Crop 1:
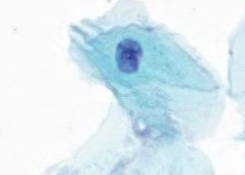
Papanicolaou-stained cervical cytology.
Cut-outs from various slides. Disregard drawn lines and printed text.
Intermediate squamous cell(s). Category: normal cellular component.
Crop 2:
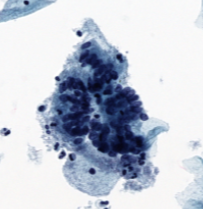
This shows endocervical glandular cell(s).
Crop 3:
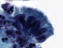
The finding here is endocervical glandular cell(s).
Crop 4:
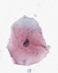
Superficial squamous cell(s).